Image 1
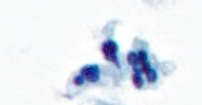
Pap test, light microscopy.
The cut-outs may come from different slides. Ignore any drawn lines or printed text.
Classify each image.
Polymorphonuclear neutrophil(s).
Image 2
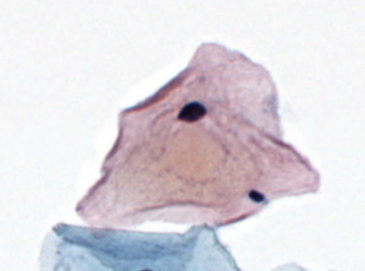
This shows superficial squamous cell(s).
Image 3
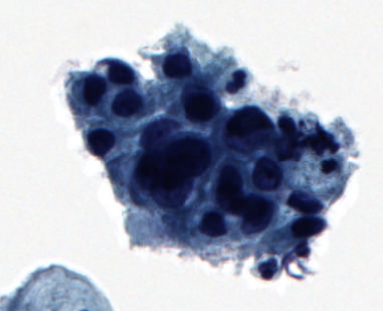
This shows high-grade squamous intraepithelial lesion (HSIL).